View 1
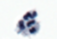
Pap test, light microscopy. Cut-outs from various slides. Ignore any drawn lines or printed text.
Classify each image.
This shows polymorphonuclear neutrophil(s).
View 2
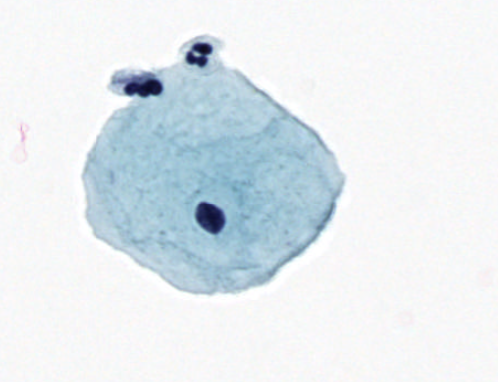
Seen here: intermediate squamous cell(s) (category: normal cellular component).
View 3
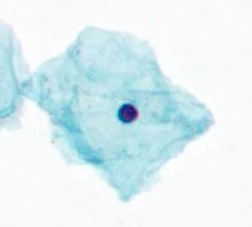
Read as superficial squamous cell(s).
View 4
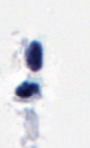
Polymorphonuclear neutrophil(s).
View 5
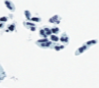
This shows polymorphonuclear neutrophil(s).
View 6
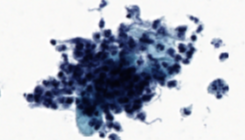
Read as polymorphonuclear neutrophil(s).